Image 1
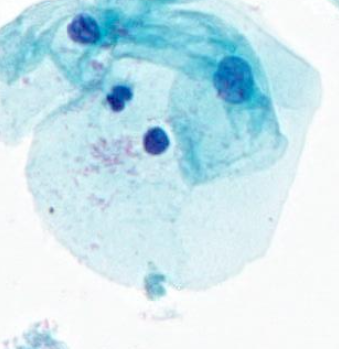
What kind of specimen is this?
Gynecologic cytology (Pap test).
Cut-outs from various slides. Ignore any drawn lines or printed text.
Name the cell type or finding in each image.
This shows superficial squamous cell(s).
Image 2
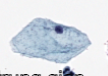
Interpretation: intermediate squamous cell(s).
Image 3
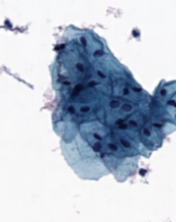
Seen here: intermediate squamous cell(s) (category: normal cellular component).
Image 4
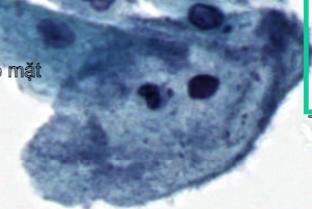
This shows shift in flora suggestive of bacterial vaginosis.
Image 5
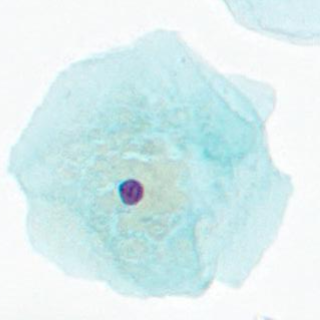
Superficial squamous cell(s). Category: normal cellular component.
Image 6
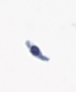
Endocervical cell(s).